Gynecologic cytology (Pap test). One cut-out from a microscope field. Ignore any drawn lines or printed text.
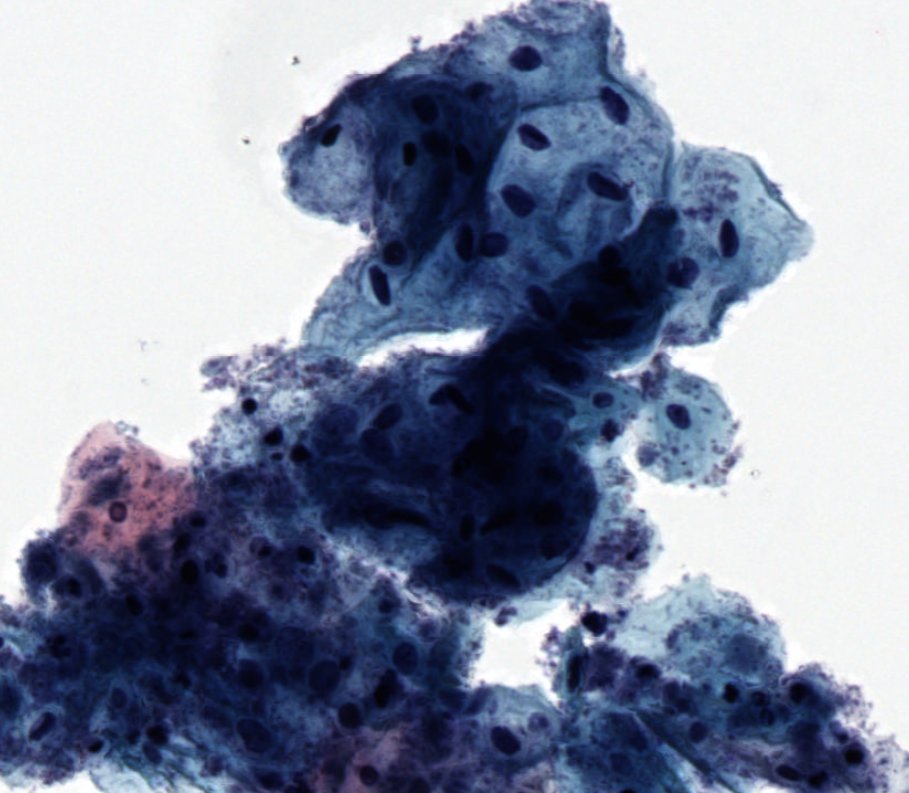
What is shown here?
Read as Gardnerella vaginalis.